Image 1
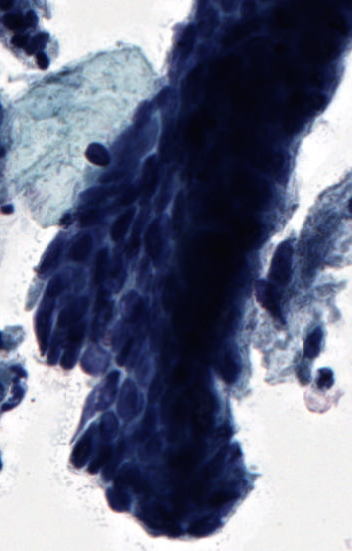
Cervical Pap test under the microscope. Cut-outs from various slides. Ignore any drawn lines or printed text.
{"finding": "atypical glandular cells, favor neoplastic", "category": "epithelial cell abnormality, glandular"}
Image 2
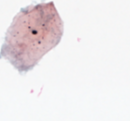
{"finding": "superficial squamous cell(s)", "category": "normal cellular component"}
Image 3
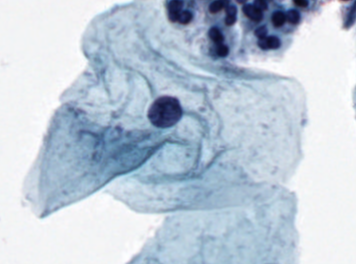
{"finding": "intermediate squamous cell(s)", "category": "normal cellular component"}
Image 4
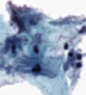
{"finding": "Gardnerella vaginalis", "category": "organism"}
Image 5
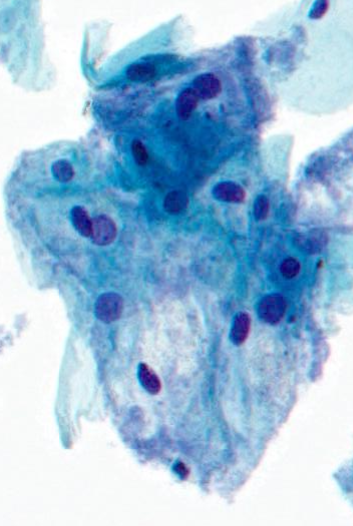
{"finding": "Gardnerella vaginalis", "category": "organism"}